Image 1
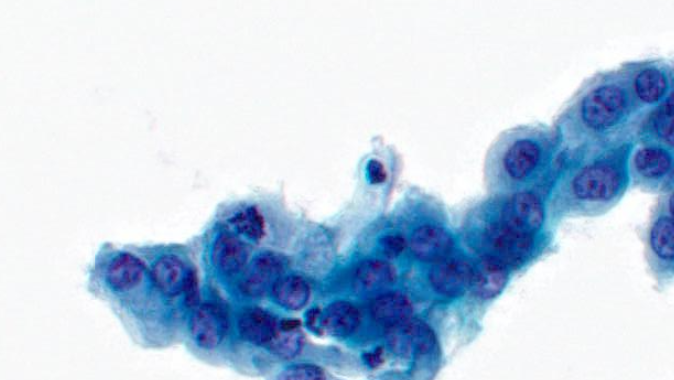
Pap test, light microscopy.
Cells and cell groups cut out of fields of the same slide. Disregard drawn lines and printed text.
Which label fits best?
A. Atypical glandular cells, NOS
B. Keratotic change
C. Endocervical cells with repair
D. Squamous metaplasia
D. Squamous metaplasia
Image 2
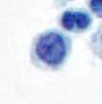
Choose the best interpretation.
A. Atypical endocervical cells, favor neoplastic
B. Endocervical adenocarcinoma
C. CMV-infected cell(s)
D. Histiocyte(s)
D. Histiocyte(s)